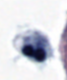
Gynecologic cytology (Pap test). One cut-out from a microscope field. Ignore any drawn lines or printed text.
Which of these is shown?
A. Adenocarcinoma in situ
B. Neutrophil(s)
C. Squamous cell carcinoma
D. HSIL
B. Neutrophil(s)